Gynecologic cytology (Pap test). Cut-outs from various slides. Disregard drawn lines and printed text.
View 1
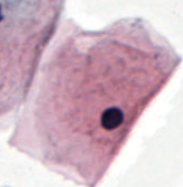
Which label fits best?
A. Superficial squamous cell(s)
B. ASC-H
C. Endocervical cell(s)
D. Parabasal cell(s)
A. Superficial squamous cell(s)
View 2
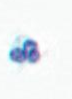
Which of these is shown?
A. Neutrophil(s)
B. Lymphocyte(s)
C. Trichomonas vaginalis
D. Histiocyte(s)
A. Neutrophil(s)